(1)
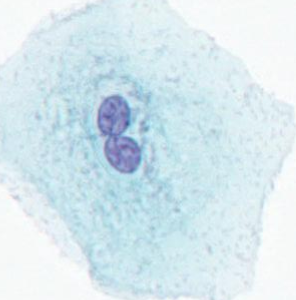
Pap test, light microscopy.
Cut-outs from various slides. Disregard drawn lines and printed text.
Intermediate squamous cell(s). Category: normal cellular component.
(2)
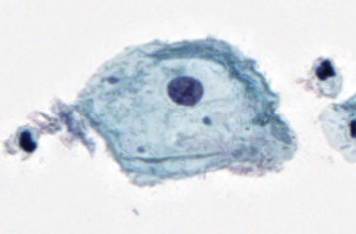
Intermediate squamous cell(s). Category: normal cellular component.
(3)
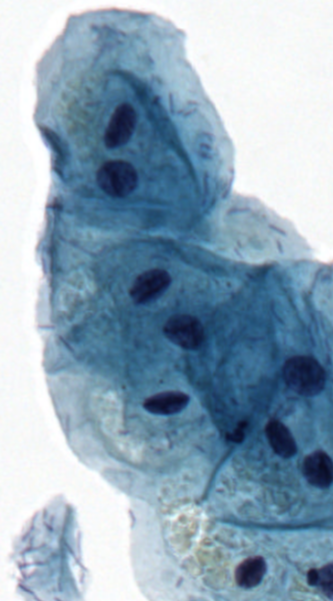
Intermediate squamous cell(s). Category: normal cellular component.
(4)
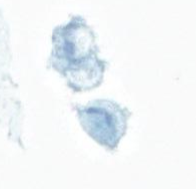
Trichomonas vaginalis.
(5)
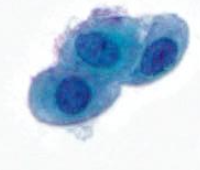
Squamous metaplasia.
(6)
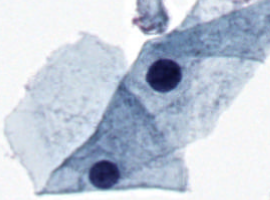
This shows intermediate squamous cell(s).